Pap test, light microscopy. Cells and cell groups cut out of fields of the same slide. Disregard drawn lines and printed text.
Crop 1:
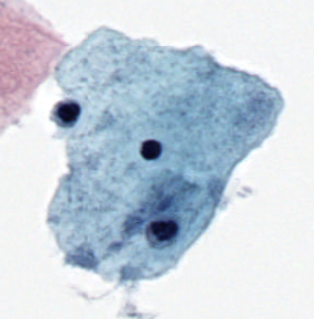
Finding: superficial squamous cell(s)
Category: normal cellular component
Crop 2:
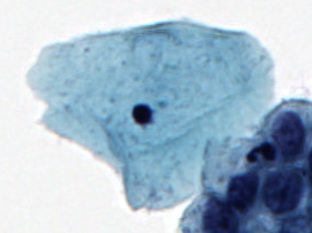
Finding: superficial squamous cell(s)
Category: normal cellular component
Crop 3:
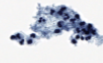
Finding: neutrophil(s)
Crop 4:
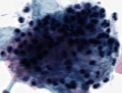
Finding: neutrophil(s)